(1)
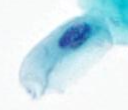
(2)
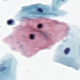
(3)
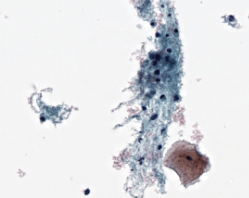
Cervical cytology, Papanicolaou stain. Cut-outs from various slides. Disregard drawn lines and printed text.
Image 1: squamous metaplasia
Image 2: superficial squamous cell(s)
Image 3: Candida spp.